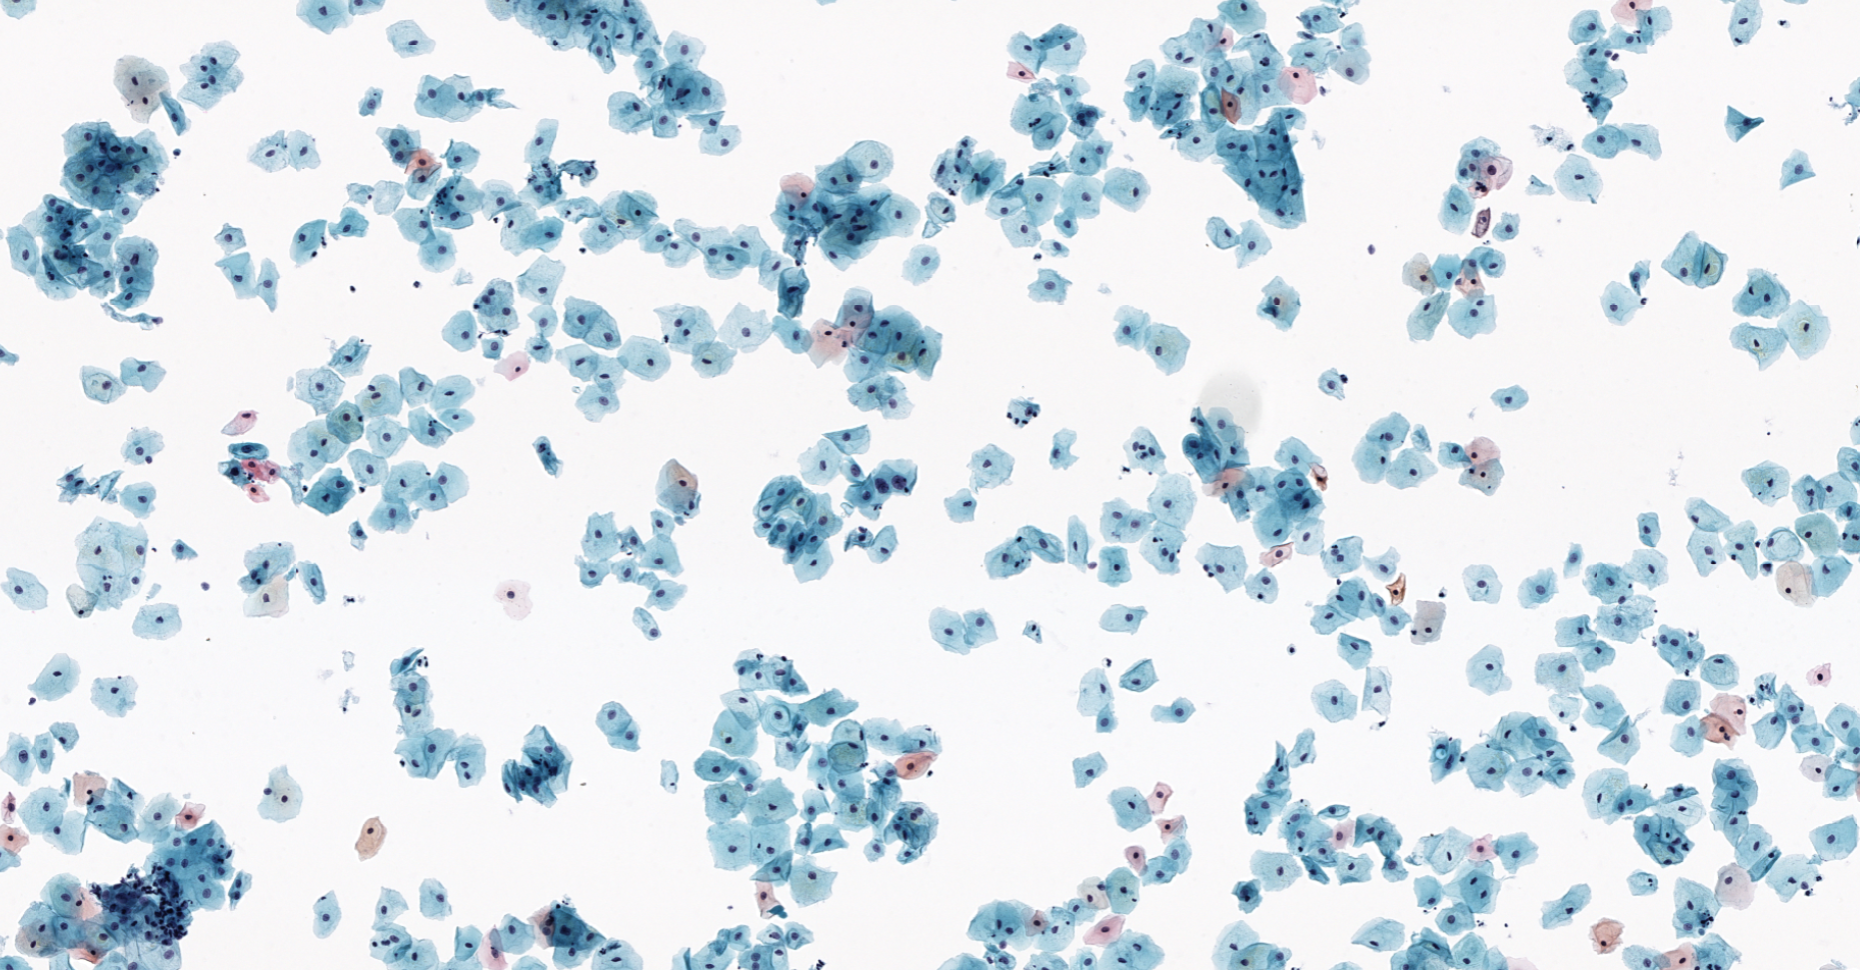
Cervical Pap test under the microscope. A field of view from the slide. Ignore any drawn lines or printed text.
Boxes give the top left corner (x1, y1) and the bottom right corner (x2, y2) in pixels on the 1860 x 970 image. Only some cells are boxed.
- x1=828, y1=440, x2=933, y2=534: LSIL